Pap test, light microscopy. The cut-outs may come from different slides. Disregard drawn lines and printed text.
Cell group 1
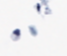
Read as Trichomonas vaginalis.
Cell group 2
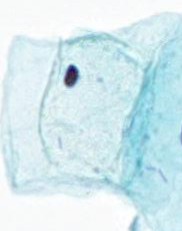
Interpretation: superficial squamous cell(s).
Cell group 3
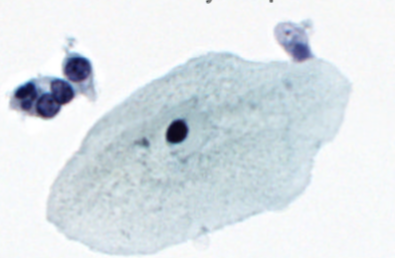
Interpretation: superficial squamous cell(s).
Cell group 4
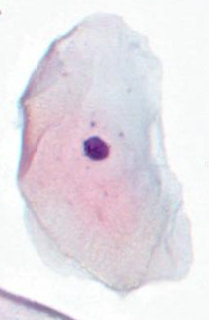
Superficial squamous cell(s). Category: normal cellular component.
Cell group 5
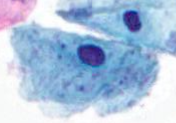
This shows intermediate squamous cell(s).